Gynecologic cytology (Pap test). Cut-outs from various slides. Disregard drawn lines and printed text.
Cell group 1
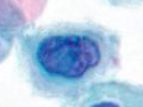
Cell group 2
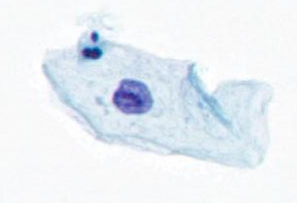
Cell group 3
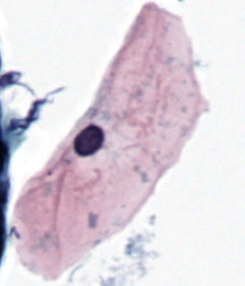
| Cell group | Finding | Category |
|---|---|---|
| 1 | ASC-H | epithelial cell abnormality, squamous |
| 2 | intermediate squamous cell(s) | normal cellular component |
| 3 | superficial squamous cell(s) | normal cellular component |